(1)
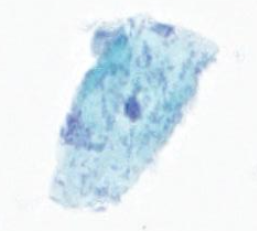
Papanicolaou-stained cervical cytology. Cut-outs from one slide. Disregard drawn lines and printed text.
Finding: superficial squamous cell(s)
Category: normal cellular component
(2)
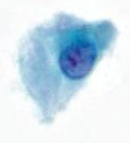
Finding: squamous metaplasia
Category: non-neoplastic finding
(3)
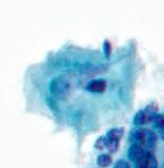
Finding: superficial squamous cell(s)
Category: normal cellular component
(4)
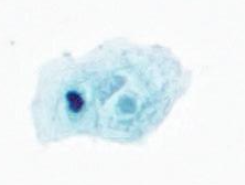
Finding: superficial squamous cell(s)
Category: normal cellular component
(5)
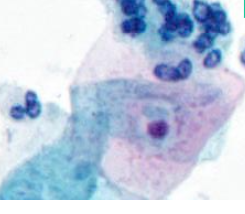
Finding: superficial squamous cell(s)
Category: normal cellular component